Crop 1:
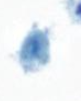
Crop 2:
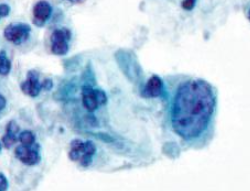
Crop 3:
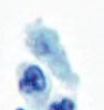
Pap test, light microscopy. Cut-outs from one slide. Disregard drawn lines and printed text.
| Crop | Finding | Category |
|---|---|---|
| 1 | Trichomonas vaginalis | organism |
| 2 | squamous metaplasia | non-neoplastic finding |
| 3 | Trichomonas vaginalis | organism |